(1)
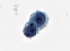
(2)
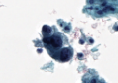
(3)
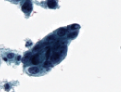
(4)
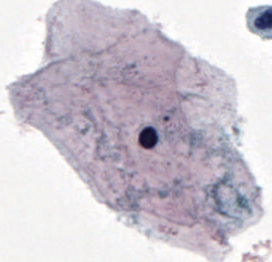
Pap test, light microscopy.
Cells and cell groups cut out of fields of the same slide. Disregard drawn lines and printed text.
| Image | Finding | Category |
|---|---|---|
| 1 | adenocarcinoma, NOS | epithelial cell abnormality, glandular |
| 2 | HSIL | epithelial cell abnormality, squamous |
| 3 | HSIL | epithelial cell abnormality, squamous |
| 4 | superficial squamous cell(s) | normal cellular component |